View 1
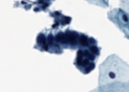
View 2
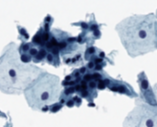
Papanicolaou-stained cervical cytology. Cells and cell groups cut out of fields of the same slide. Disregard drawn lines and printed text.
View 1: parabasal cell(s)
View 2: parabasal cell(s)